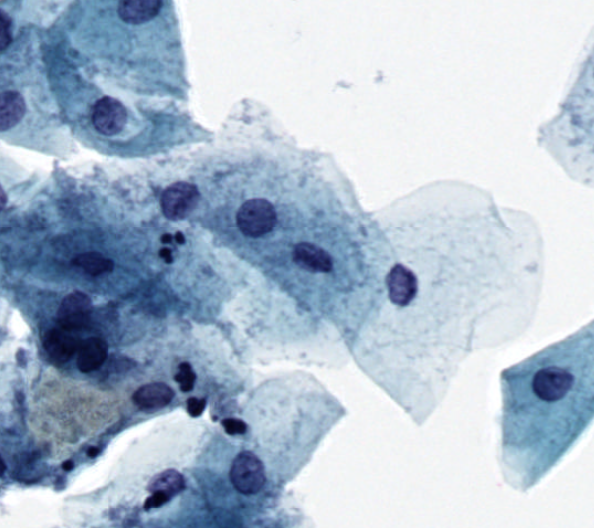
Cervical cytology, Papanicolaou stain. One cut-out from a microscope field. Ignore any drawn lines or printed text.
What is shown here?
Intermediate squamous cell(s). Category: normal cellular component.